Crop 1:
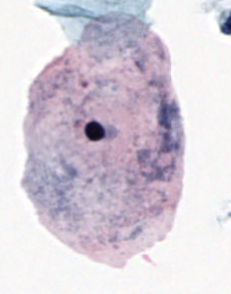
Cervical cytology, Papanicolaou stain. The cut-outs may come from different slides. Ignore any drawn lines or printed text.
Superficial squamous cell(s).
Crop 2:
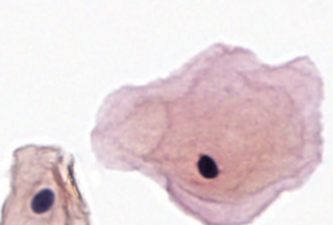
Superficial squamous cell(s). Category: normal cellular component.
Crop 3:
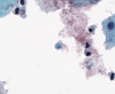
Seen here: Trichomonas vaginalis (category: organism).
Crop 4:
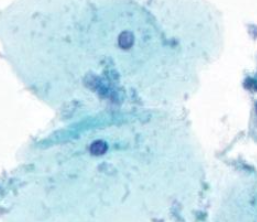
This shows superficial squamous cell(s).
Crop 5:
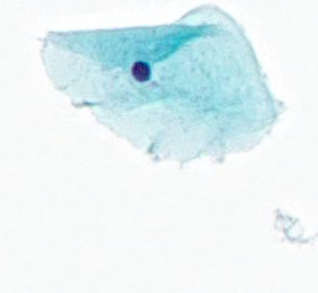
Interpretation: superficial squamous cell(s).